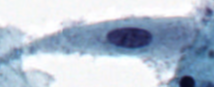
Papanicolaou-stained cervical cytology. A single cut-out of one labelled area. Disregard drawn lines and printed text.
Finding: atypical squamous cells, cannot exclude HSIL (ASC-H)
Category: epithelial cell abnormality, squamous